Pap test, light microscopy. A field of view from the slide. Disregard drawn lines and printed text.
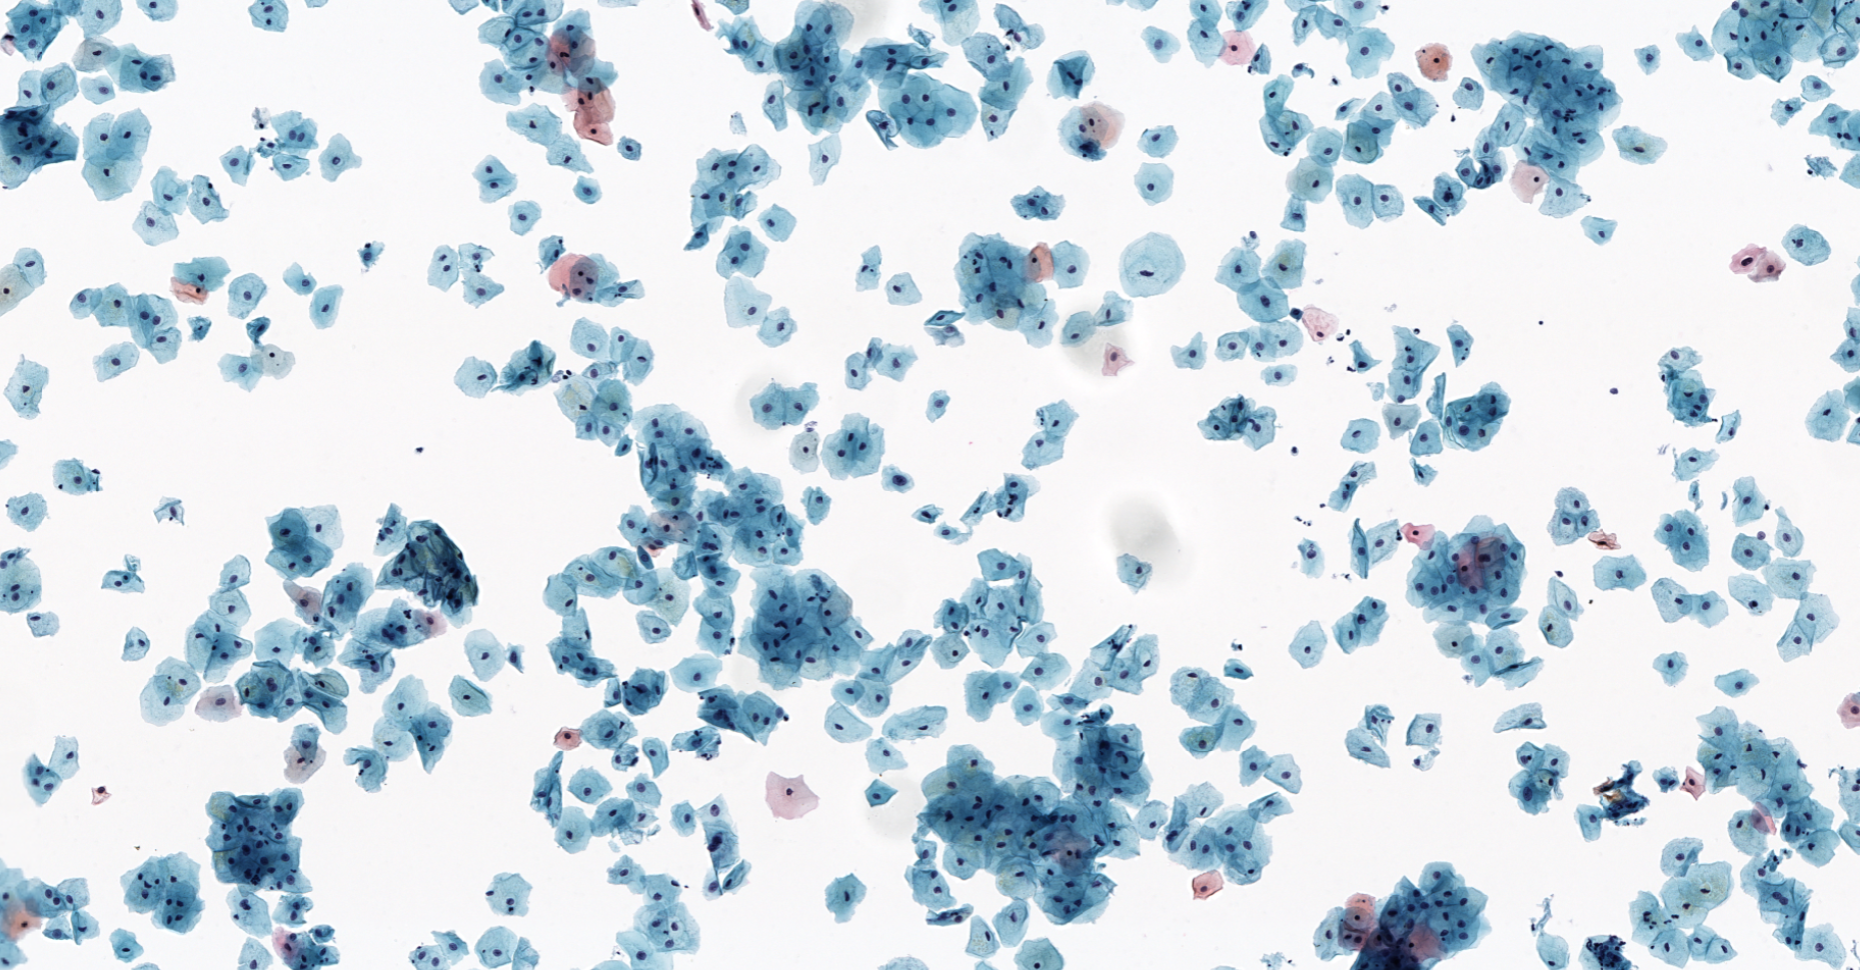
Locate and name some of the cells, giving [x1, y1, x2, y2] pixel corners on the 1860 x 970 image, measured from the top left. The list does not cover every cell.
- [843, 442, 959, 525]: ASC-US